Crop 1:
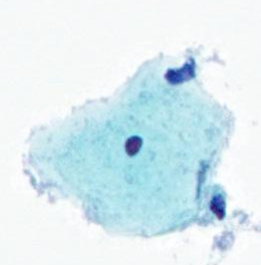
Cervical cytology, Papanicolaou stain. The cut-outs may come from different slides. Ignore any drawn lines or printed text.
{"finding": "superficial squamous cell(s)", "category": "normal cellular component"}
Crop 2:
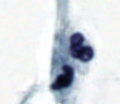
{"finding": "neutrophil(s)"}